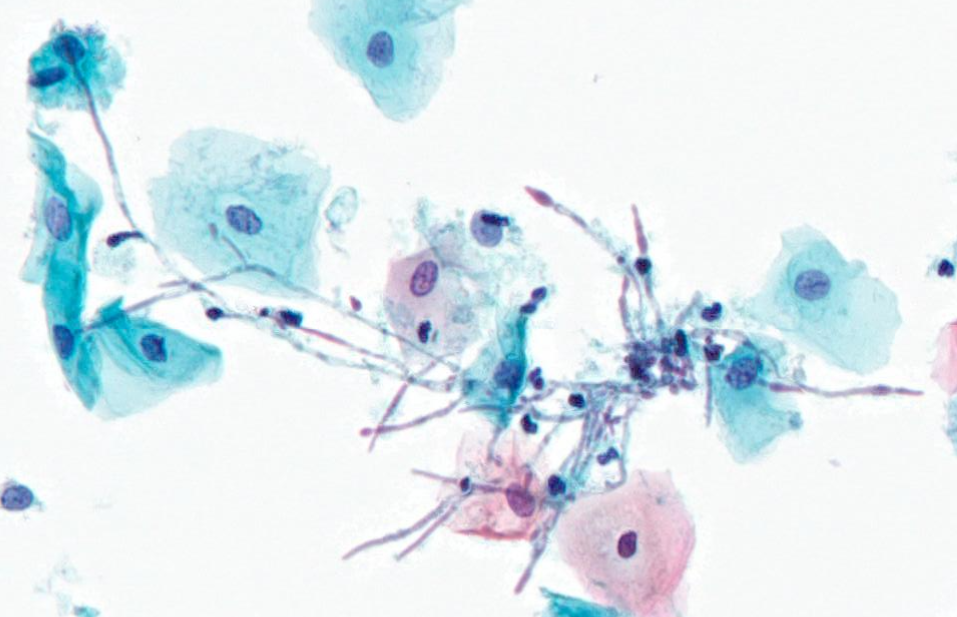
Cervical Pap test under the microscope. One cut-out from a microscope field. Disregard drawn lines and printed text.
Candida spp.